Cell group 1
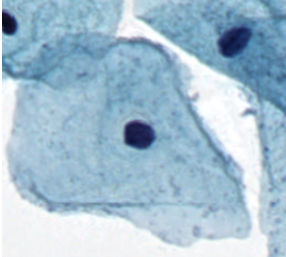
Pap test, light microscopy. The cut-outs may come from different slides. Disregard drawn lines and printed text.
{"finding": "intermediate squamous cell(s)", "category": "normal cellular component"}
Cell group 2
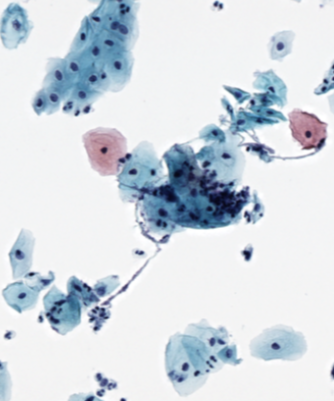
{"finding": "Candida spp.", "category": "organism"}